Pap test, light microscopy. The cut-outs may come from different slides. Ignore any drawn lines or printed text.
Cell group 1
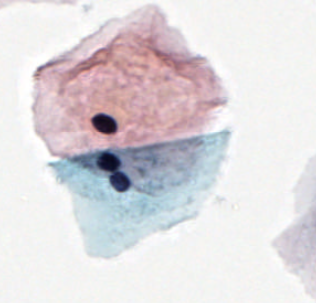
This shows superficial squamous cell(s).
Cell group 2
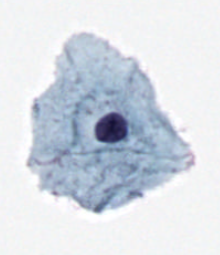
Interpretation: intermediate squamous cell(s).
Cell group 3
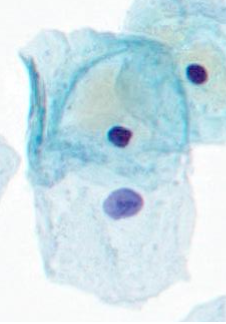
Seen here: intermediate squamous cell(s) (category: normal cellular component).